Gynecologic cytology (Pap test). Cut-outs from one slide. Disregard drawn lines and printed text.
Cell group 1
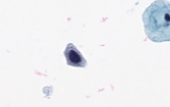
ASC-H. Category: epithelial cell abnormality, squamous.
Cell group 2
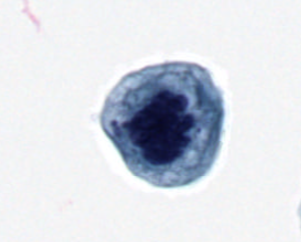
ASC-H.
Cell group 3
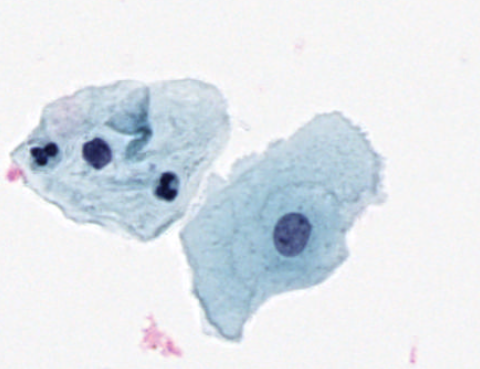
Intermediate squamous cell(s).
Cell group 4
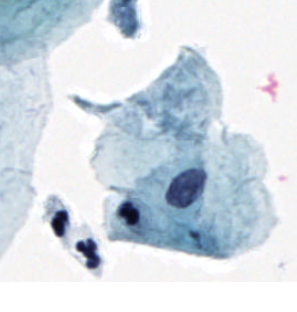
Seen here: intermediate squamous cell(s) (category: normal cellular component).
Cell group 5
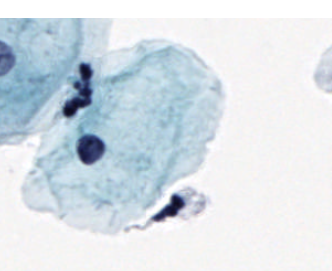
Interpretation: intermediate squamous cell(s).
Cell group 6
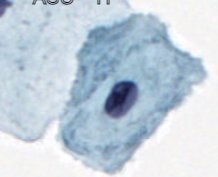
Seen here: intermediate squamous cell(s) (category: normal cellular component).
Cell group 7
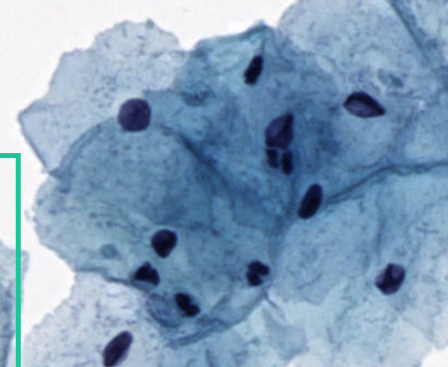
Seen here: intermediate squamous cell(s) (category: normal cellular component).
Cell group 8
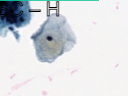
Interpretation: pregnancy-associated change.